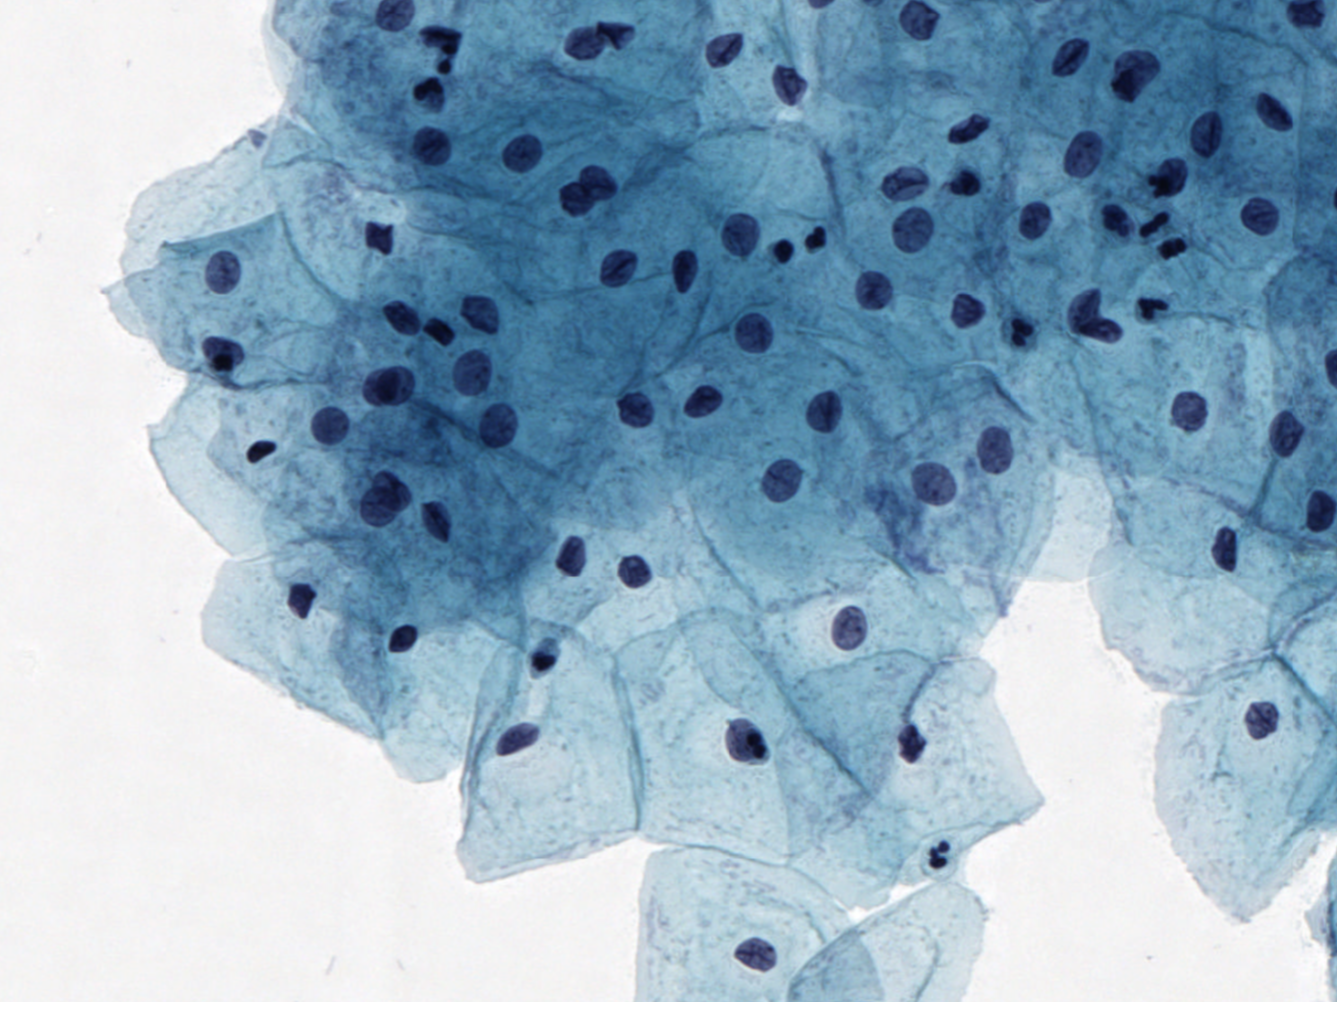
Pap test, light microscopy.
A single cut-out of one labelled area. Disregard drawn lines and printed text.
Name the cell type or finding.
Interpretation: intermediate squamous cell(s).